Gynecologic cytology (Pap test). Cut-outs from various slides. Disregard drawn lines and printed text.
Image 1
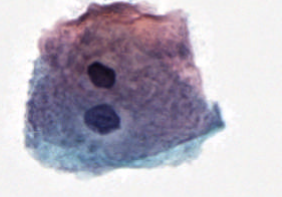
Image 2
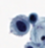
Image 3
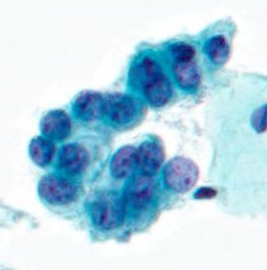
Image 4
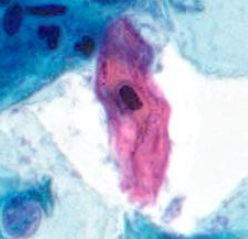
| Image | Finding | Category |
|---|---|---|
| 1 | intermediate squamous cell(s) | normal cellular component |
| 2 | HSIL | epithelial cell abnormality, squamous |
| 3 | endocervical cell(s) | normal cellular component |
| 4 | superficial squamous cell(s) | normal cellular component |